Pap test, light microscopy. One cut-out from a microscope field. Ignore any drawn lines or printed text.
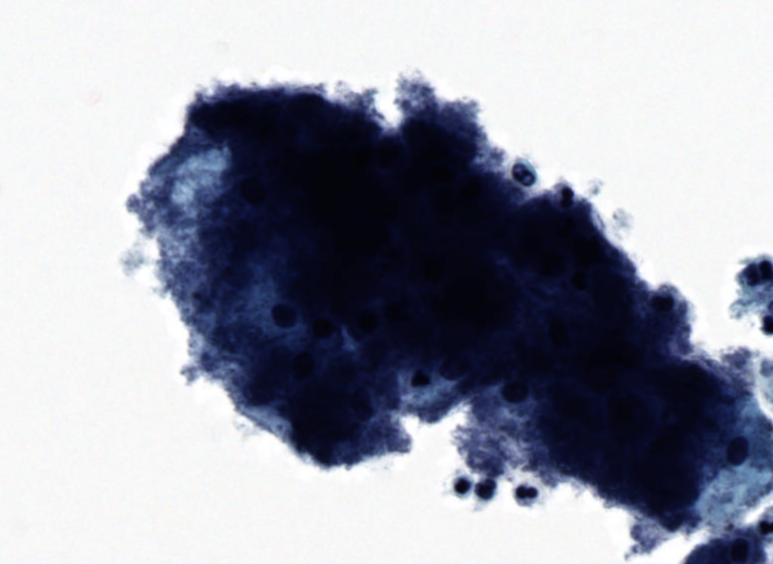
This shows Gardnerella vaginalis (shift in flora suggestive of bacterial vaginosis).